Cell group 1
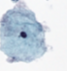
Gynecologic cytology (Pap test).
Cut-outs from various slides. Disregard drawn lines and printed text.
Seen here: superficial squamous cell(s) (category: normal cellular component).
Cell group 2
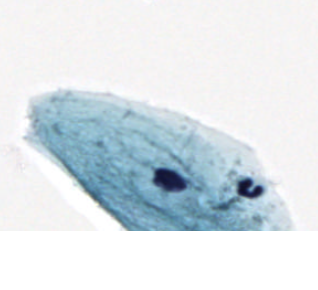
This shows superficial squamous cell(s).
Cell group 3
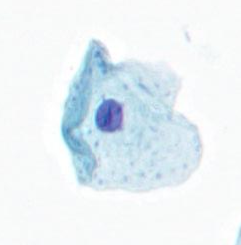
Read as intermediate squamous cell(s).
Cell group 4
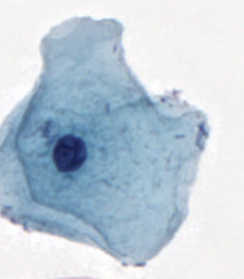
Interpretation: intermediate squamous cell(s).
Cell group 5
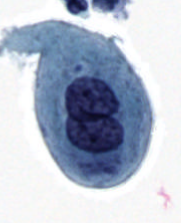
LSIL. Category: epithelial cell abnormality, squamous.
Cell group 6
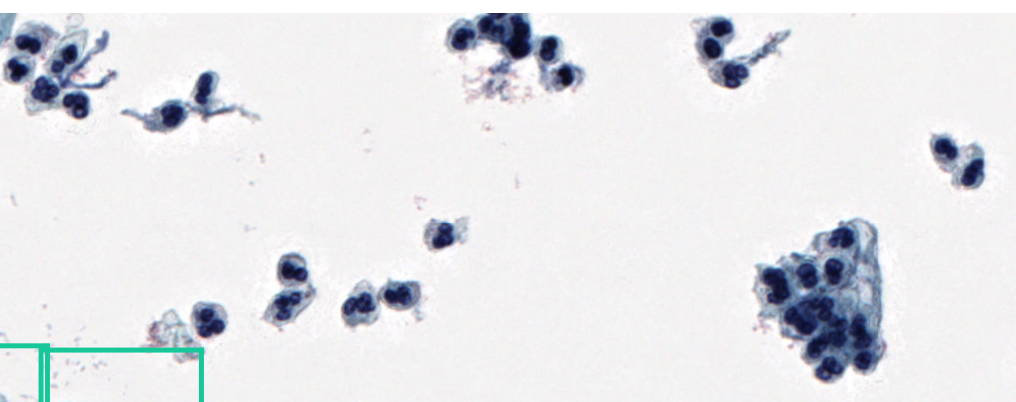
Interpretation: neutrophil(s).